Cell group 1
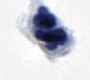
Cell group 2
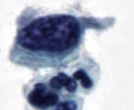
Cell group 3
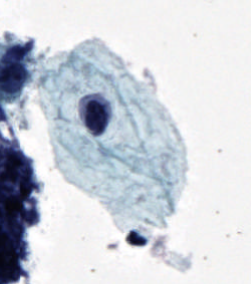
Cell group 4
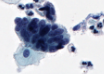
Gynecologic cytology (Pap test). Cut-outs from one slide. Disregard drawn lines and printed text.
Cell group 1: polymorphonuclear neutrophil(s)
Cell group 2: atypical squamous cells, cannot exclude HSIL (ASC-H)
Cell group 3: intermediate squamous cell(s)
Cell group 4: endocervical adenocarcinoma